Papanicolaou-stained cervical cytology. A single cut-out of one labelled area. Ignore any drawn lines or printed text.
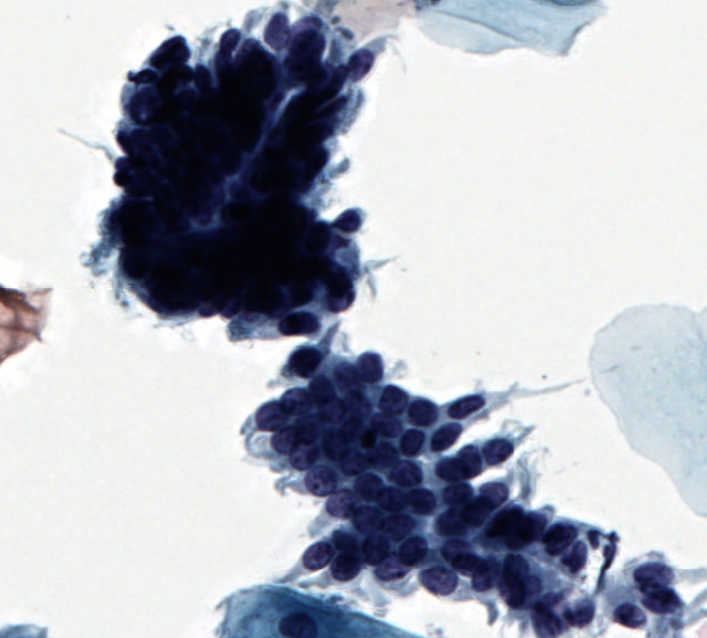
Finding: endocervical cell(s)
Category: normal cellular component